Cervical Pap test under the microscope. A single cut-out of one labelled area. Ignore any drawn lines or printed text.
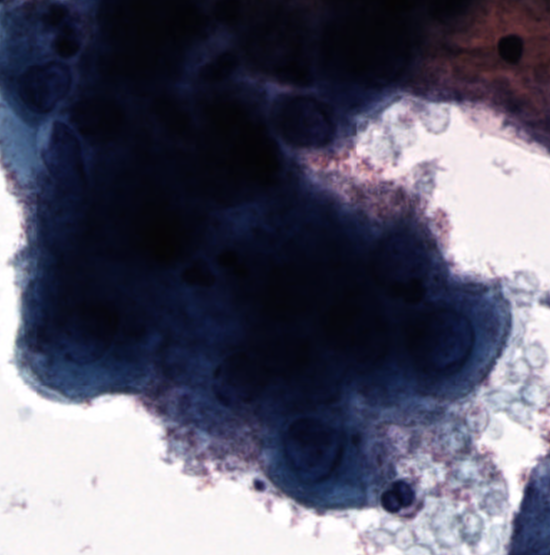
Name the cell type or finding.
The finding here is cellular changes consistent with herpes simplex virus.